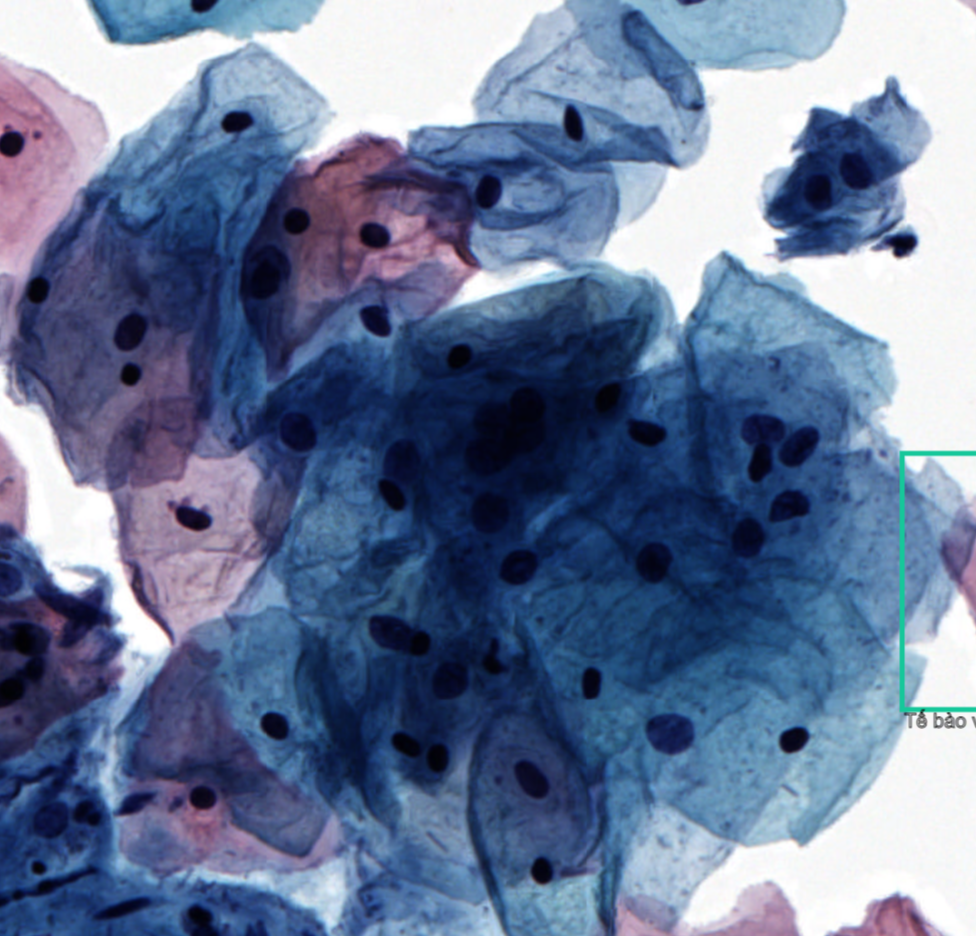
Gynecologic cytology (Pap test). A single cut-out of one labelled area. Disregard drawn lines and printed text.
Seen here: intermediate squamous cell(s) (category: normal cellular component).